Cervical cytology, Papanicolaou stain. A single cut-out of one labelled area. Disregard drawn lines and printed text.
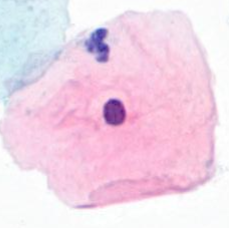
Finding: superficial squamous cell(s)
Category: normal cellular component